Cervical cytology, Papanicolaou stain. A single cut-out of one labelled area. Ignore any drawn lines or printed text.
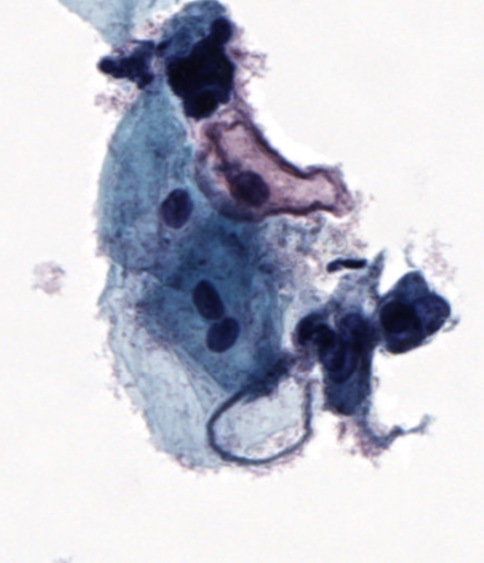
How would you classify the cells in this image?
Intermediate squamous cell(s).